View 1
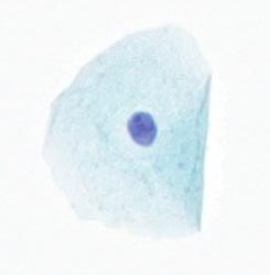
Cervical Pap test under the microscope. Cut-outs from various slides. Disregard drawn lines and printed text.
Intermediate squamous cell(s). Category: normal cellular component.
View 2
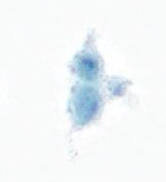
Trichomonas vaginalis.
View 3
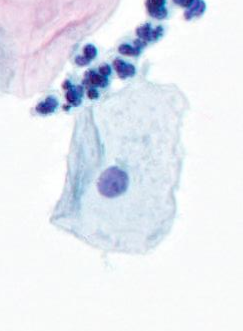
Seen here: intermediate squamous cell(s) (category: normal cellular component).
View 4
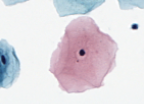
Seen here: superficial squamous cell(s) (category: normal cellular component).
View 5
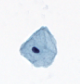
This shows intermediate squamous cell(s).
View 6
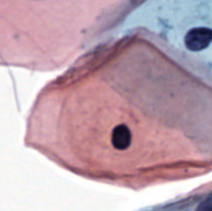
Read as superficial squamous cell(s).
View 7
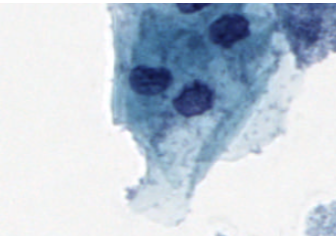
This shows intermediate squamous cell(s).
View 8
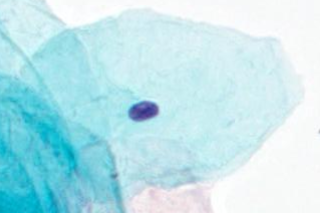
Seen here: superficial squamous cell(s) (category: normal cellular component).